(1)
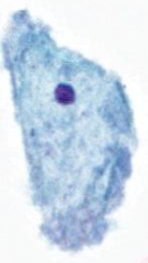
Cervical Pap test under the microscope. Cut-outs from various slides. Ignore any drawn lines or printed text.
{"finding": "Gardnerella vaginalis", "category": "organism"}
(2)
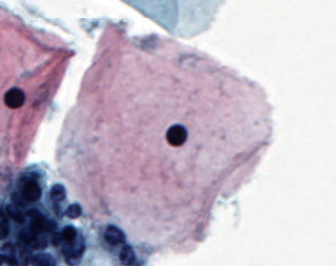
{"finding": "superficial squamous cell(s)", "category": "normal cellular component"}
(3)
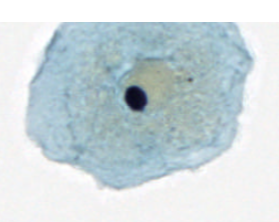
{"finding": "intermediate squamous cell(s)", "category": "normal cellular component"}